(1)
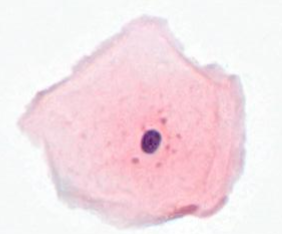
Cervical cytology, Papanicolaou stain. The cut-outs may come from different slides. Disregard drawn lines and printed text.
Seen here: superficial squamous cell(s) (category: normal cellular component).
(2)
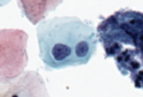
Low-grade squamous intraepithelial lesion (LSIL). Category: epithelial cell abnormality, squamous.
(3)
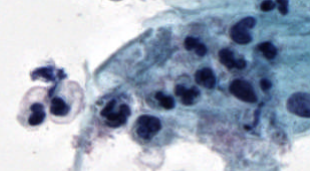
This shows neutrophil(s).